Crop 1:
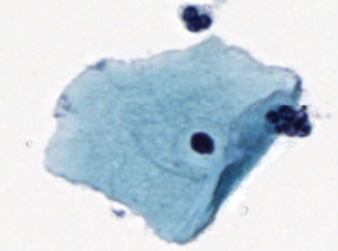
Papanicolaou-stained cervical cytology.
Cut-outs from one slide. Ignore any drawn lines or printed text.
Read as superficial squamous cell(s).
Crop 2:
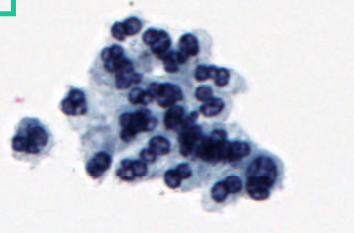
Interpretation: polymorphonuclear neutrophil(s).
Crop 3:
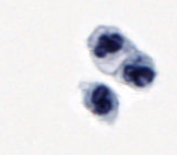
Polymorphonuclear neutrophil(s).
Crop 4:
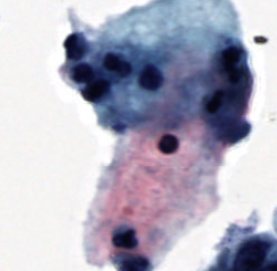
Shift in flora suggestive of bacterial vaginosis. Category: organism.
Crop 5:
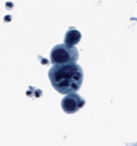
Interpretation: ASC-H.